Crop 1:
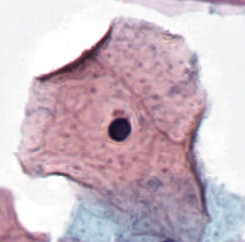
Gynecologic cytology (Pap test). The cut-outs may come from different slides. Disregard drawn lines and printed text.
{"finding": "superficial squamous cell(s)", "category": "normal cellular component"}
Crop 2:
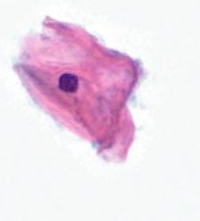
{"finding": "superficial squamous cell(s)", "category": "normal cellular component"}
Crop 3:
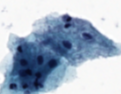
{"finding": "Gardnerella vaginalis", "category": "organism"}